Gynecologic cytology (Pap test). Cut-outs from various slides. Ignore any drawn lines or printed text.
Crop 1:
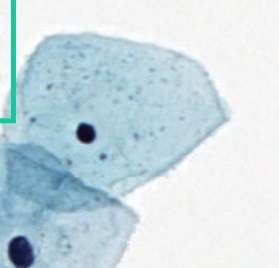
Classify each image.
Seen here: superficial squamous cell(s) (category: normal cellular component).
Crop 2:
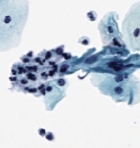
Polymorphonuclear neutrophil(s).
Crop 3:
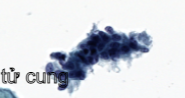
Interpretation: atypical glandular cells, favor neoplastic.
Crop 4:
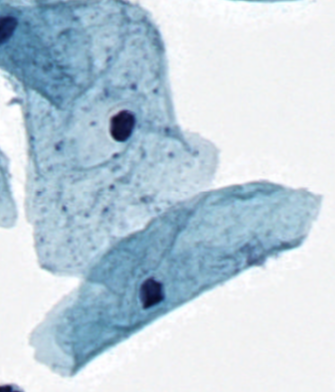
Read as superficial squamous cell(s).
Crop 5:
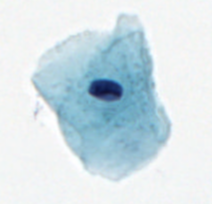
Intermediate squamous cell(s).
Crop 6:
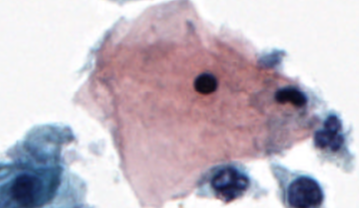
The finding here is superficial squamous cell(s).